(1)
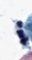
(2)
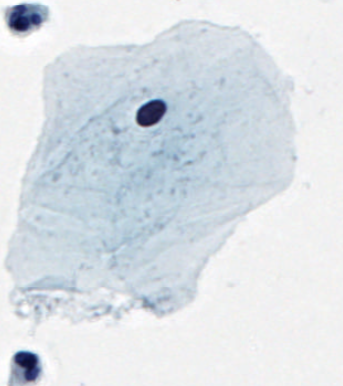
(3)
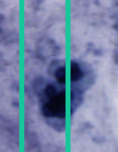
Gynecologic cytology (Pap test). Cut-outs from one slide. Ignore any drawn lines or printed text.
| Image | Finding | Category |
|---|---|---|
| 1 | neutrophil(s) | - |
| 2 | superficial squamous cell(s) | normal cellular component |
| 3 | neutrophil(s) | - |